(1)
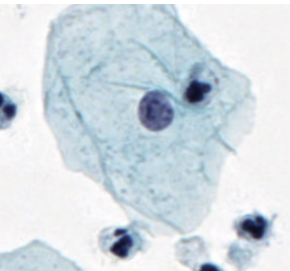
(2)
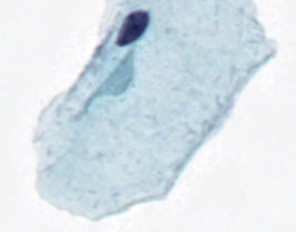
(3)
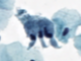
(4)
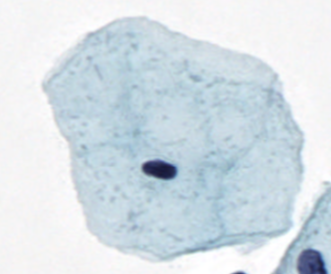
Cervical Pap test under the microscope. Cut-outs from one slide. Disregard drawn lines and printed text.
Image 1: intermediate squamous cell(s)
Image 2: intermediate squamous cell(s)
Image 3: endocervical glandular cell(s)
Image 4: superficial squamous cell(s)